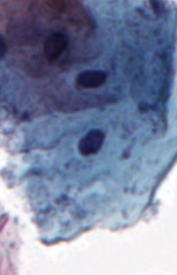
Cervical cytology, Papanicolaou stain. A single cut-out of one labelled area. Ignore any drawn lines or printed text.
Superficial squamous cell(s).